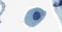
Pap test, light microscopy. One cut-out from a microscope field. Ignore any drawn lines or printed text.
Interpretation: intermediate squamous cell(s).